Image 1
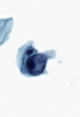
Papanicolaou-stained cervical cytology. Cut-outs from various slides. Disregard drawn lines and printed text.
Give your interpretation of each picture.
The finding here is atypical squamous cells of undetermined significance (ASC-US).
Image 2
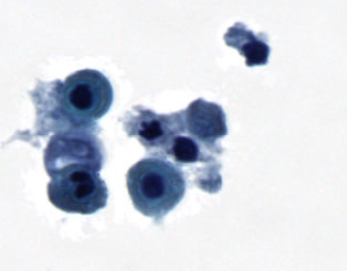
The finding here is parabasal cell(s).
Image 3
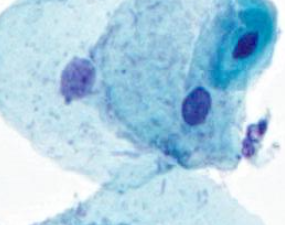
Gardnerella vaginalis (shift in flora suggestive of bacterial vaginosis). Category: organism.
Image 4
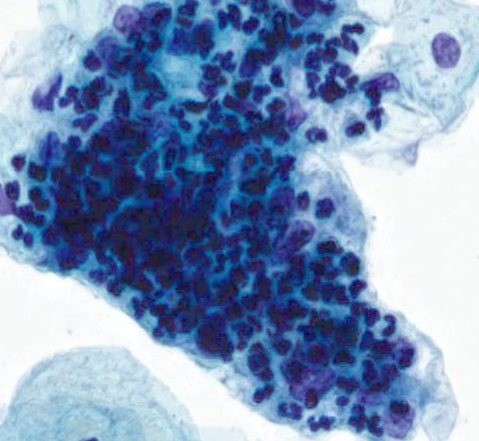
Read as polymorphonuclear neutrophil(s).
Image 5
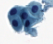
Interpretation: squamous metaplasia.
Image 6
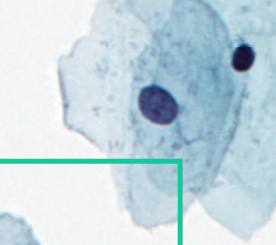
Read as intermediate squamous cell(s).